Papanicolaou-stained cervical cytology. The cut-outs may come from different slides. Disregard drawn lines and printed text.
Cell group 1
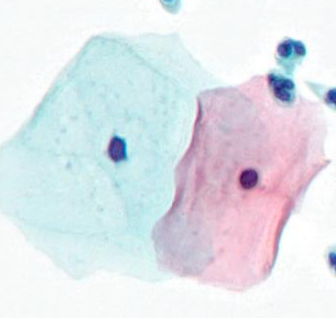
Interpretation: superficial squamous cell(s).
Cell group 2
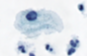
Squamous metaplasia. Category: non-neoplastic finding.
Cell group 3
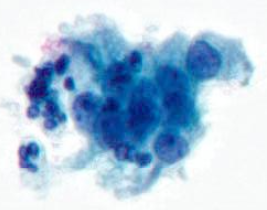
The finding here is endometrial cells.